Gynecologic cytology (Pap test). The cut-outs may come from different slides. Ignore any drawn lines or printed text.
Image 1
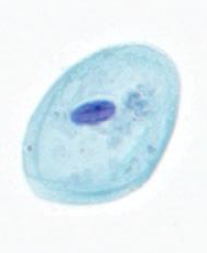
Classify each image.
Intermediate squamous cell(s). Category: normal cellular component.
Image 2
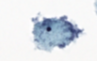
This shows Gardnerella vaginalis (shift in flora suggestive of bacterial vaginosis).
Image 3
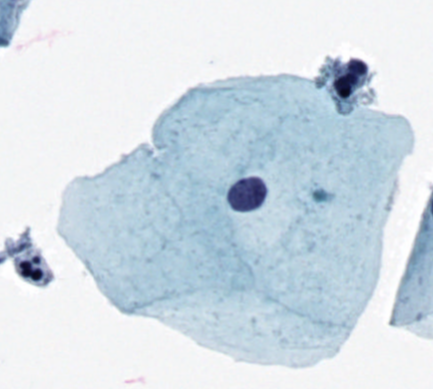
Read as intermediate squamous cell(s).
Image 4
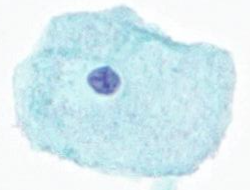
Intermediate squamous cell(s). Category: normal cellular component.
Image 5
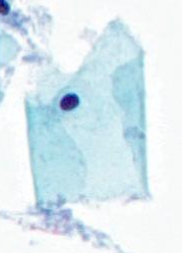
The finding here is superficial squamous cell(s).
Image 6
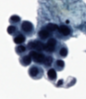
Seen here: endocervical glandular cell(s) (category: normal cellular component).